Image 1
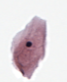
Cervical Pap test under the microscope.
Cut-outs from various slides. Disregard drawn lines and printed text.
Superficial squamous cell(s). Category: normal cellular component.
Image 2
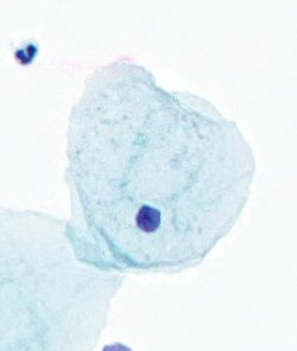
Superficial squamous cell(s). Category: normal cellular component.
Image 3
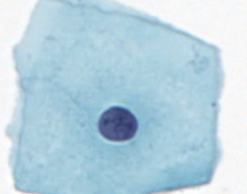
Interpretation: intermediate squamous cell(s).
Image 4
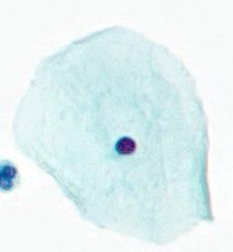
Seen here: superficial squamous cell(s) (category: normal cellular component).
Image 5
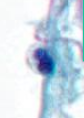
This shows polymorphonuclear neutrophil(s).
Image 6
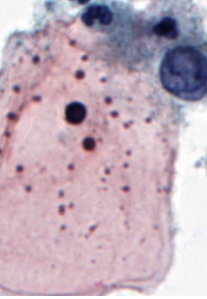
Read as superficial squamous cell(s).
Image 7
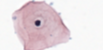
Read as superficial squamous cell(s).
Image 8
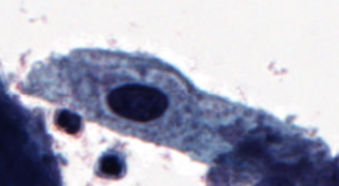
Seen here: squamous metaplasia (category: non-neoplastic finding).